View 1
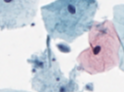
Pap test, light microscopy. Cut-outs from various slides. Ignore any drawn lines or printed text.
Trichomonas vaginalis.
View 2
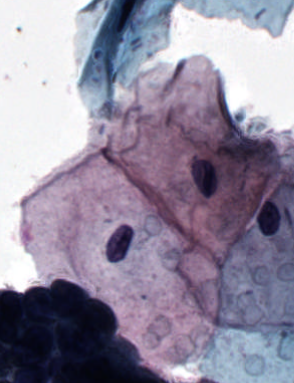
Seen here: superficial squamous cell(s) (category: normal cellular component).
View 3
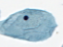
This shows superficial squamous cell(s).